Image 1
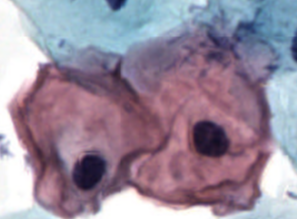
Gynecologic cytology (Pap test).
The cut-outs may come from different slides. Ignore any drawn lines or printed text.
Low-grade squamous intraepithelial lesion (LSIL). Category: epithelial cell abnormality, squamous.
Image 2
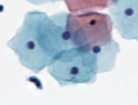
This shows intermediate squamous cell(s).
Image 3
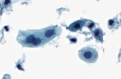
This shows parabasal cell(s).
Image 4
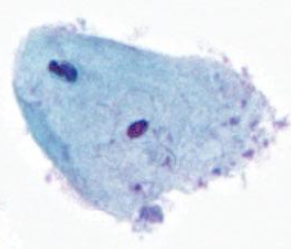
This shows superficial squamous cell(s).
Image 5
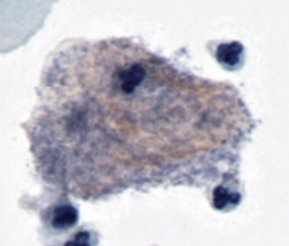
Gardnerella vaginalis.